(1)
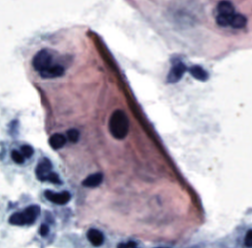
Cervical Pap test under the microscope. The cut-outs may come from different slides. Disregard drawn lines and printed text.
Read as superficial squamous cell(s).
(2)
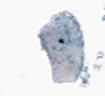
Seen here: Gardnerella vaginalis (shift in flora suggestive of bacterial vaginosis) (category: organism).
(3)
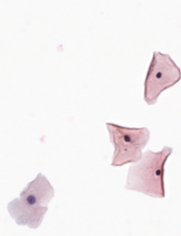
This shows superficial squamous cell(s).
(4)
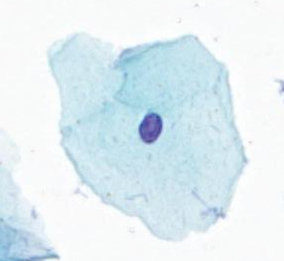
The finding here is intermediate squamous cell(s).
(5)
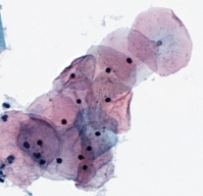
Interpretation: superficial squamous cell(s).